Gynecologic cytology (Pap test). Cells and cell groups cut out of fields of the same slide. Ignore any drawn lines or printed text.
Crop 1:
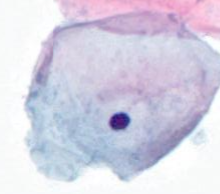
{"finding": "superficial squamous cell(s)", "category": "normal cellular component"}
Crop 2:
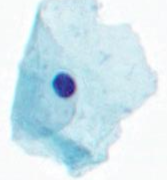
{"finding": "superficial squamous cell(s)", "category": "normal cellular component"}
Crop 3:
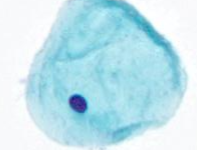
{"finding": "superficial squamous cell(s)", "category": "normal cellular component"}
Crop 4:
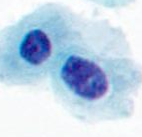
{"finding": "ASC-H", "category": "epithelial cell abnormality, squamous"}
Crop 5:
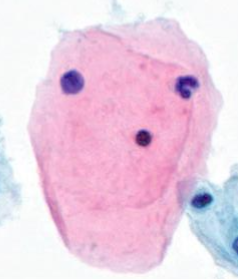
{"finding": "superficial squamous cell(s)", "category": "normal cellular component"}
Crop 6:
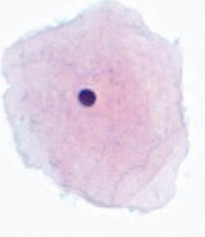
{"finding": "superficial squamous cell(s)", "category": "normal cellular component"}
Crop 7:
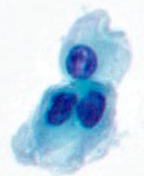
{"finding": "LSIL", "category": "epithelial cell abnormality, squamous"}
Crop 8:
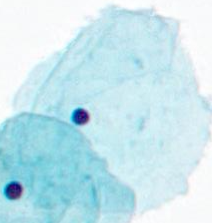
{"finding": "superficial squamous cell(s)", "category": "normal cellular component"}